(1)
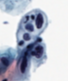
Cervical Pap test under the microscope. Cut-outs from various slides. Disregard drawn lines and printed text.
Finding: atypical squamous cells, cannot exclude HSIL (ASC-H)
Category: epithelial cell abnormality, squamous
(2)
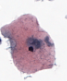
Finding: superficial squamous cell(s)
Category: normal cellular component
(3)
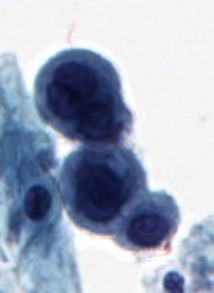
Finding: atypical squamous cells, cannot exclude HSIL (ASC-H)
Category: epithelial cell abnormality, squamous
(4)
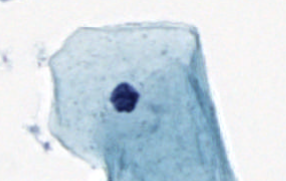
Finding: intermediate squamous cell(s)
Category: normal cellular component